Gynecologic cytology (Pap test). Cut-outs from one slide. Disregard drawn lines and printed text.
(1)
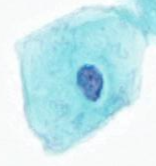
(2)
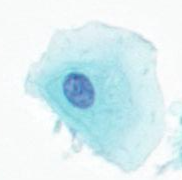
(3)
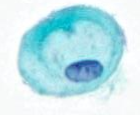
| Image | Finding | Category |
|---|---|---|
| 1 | intermediate squamous cell(s) | normal cellular component |
| 2 | intermediate squamous cell(s) | normal cellular component |
| 3 | parabasal cell(s) | normal cellular component |